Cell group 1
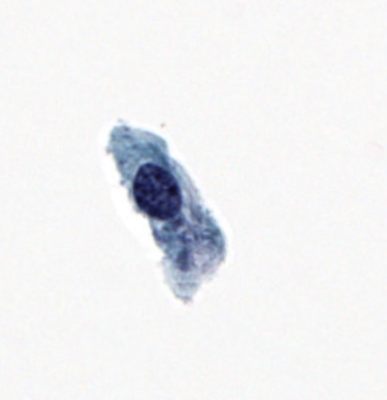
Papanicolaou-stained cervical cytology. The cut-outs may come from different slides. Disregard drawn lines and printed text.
Read as LSIL.
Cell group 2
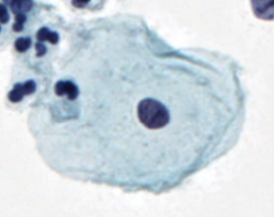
Superficial squamous cell(s).
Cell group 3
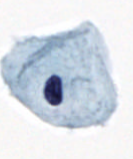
The finding here is superficial squamous cell(s).
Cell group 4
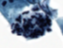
Read as neutrophil(s).
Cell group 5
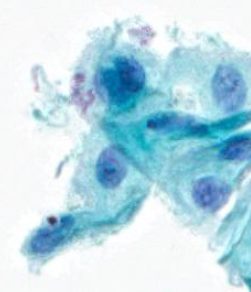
Squamous metaplasia.